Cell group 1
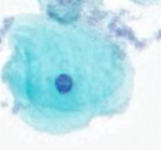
Cervical Pap test under the microscope.
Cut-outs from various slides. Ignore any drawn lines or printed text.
Finding: superficial squamous cell(s)
Category: normal cellular component
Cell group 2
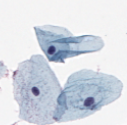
Finding: intermediate squamous cell(s)
Category: normal cellular component
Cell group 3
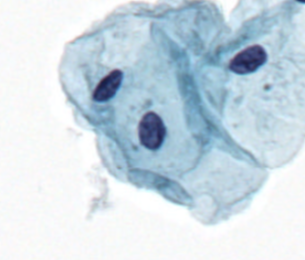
Finding: intermediate squamous cell(s)
Category: normal cellular component
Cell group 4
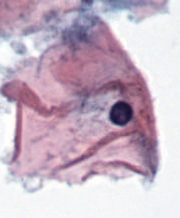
Finding: superficial squamous cell(s)
Category: normal cellular component
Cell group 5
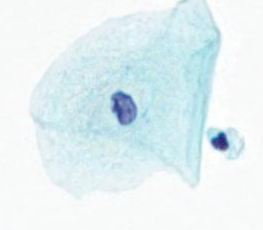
Finding: intermediate squamous cell(s)
Category: normal cellular component